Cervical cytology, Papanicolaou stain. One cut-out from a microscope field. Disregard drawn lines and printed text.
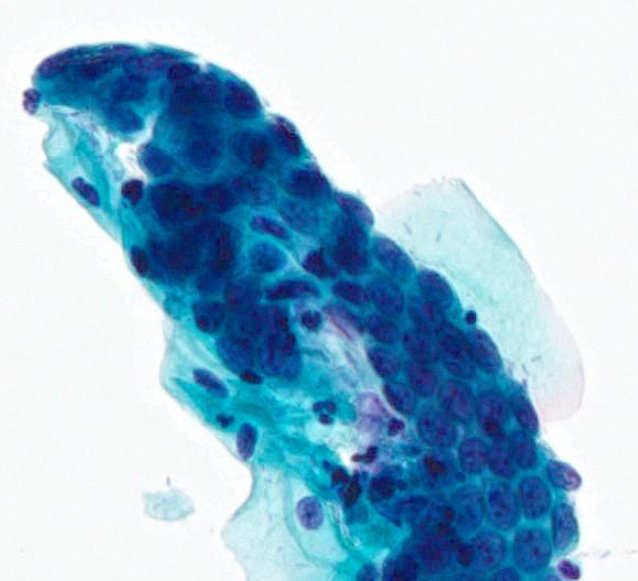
Endocervical glandular cell(s). Category: normal cellular component.